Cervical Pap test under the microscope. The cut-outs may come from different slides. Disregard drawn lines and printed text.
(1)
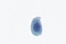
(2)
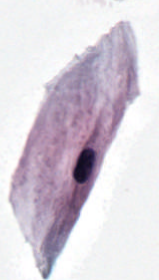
Image 1: parabasal cell(s)
Image 2: superficial squamous cell(s)